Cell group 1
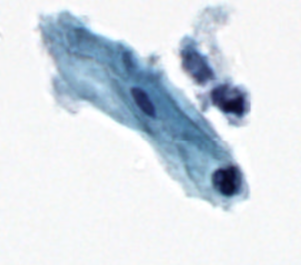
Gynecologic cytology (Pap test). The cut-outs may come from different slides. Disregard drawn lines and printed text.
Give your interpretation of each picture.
Seen here: superficial squamous cell(s) (category: normal cellular component).
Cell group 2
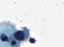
Atypical glandular cells, favor neoplastic.
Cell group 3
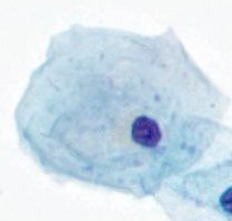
Read as intermediate squamous cell(s).
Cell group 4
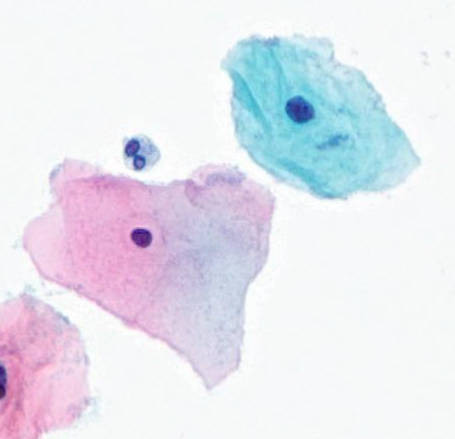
Read as superficial squamous cell(s).